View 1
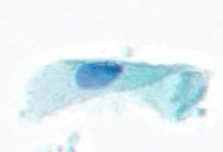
Cervical cytology, Papanicolaou stain.
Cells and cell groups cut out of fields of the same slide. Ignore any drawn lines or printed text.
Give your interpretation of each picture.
Read as squamous metaplasia.
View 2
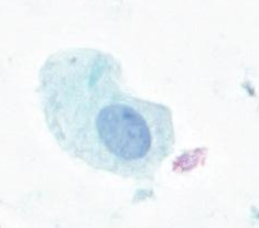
The finding here is squamous metaplasia.
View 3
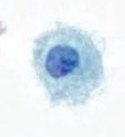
Seen here: squamous metaplasia (category: non-neoplastic finding).